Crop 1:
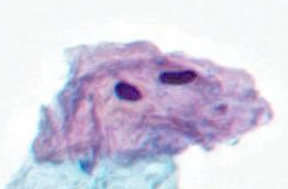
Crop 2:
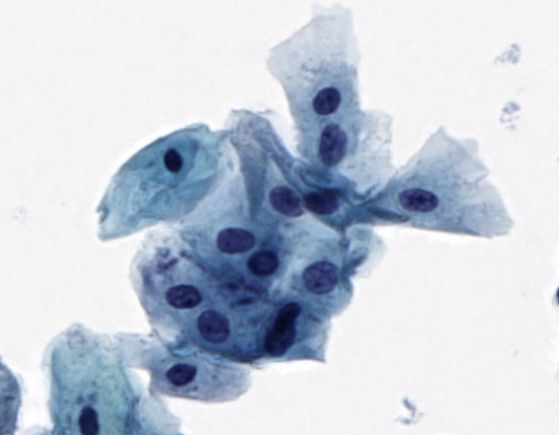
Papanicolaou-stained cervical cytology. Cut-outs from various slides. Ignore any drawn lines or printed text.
Crop 1: superficial squamous cell(s)
Crop 2: intermediate squamous cell(s)